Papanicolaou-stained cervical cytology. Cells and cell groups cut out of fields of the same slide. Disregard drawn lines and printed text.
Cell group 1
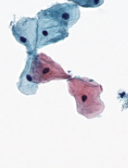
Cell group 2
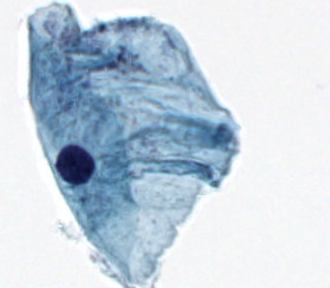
{"cell_group_1": "superficial squamous cell(s)", "cell_group_2": "intermediate squamous cell(s)"}